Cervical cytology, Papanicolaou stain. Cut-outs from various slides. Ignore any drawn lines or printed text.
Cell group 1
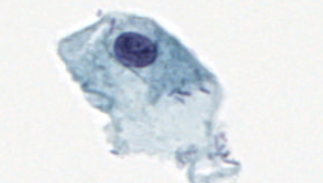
Intermediate squamous cell(s). Category: normal cellular component.
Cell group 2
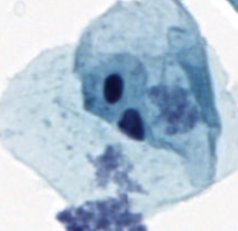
Superficial squamous cell(s).
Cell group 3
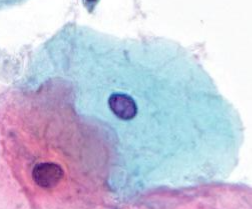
Interpretation: superficial squamous cell(s).
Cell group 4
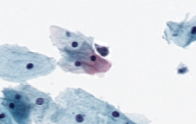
Shift in flora suggestive of bacterial vaginosis. Category: organism.
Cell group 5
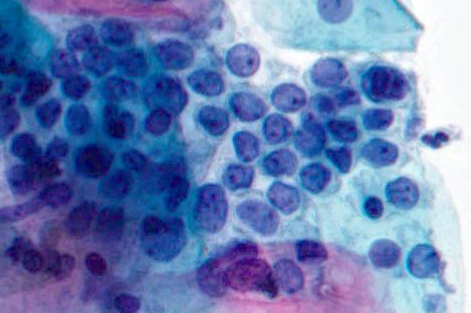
Read as endocervical cell(s).
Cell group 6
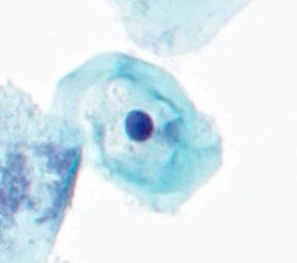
Atypical squamous cells of undetermined significance (ASC-US).